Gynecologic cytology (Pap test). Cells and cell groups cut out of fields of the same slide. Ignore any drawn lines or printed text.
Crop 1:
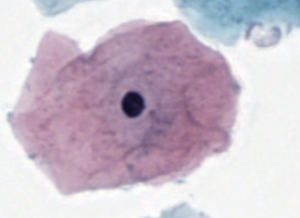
The finding here is superficial squamous cell(s).
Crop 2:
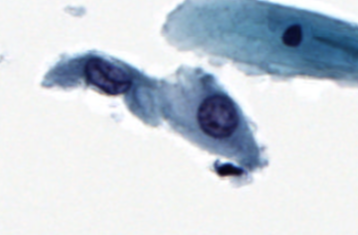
This shows ASC-US.
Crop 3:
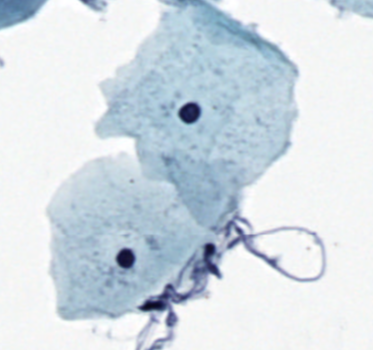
Read as superficial squamous cell(s).
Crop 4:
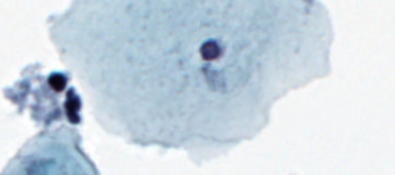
Superficial squamous cell(s).